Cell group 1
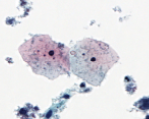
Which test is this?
Gynecologic cytology (Pap test).
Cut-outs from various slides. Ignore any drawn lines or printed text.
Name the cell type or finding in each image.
Superficial squamous cell(s).
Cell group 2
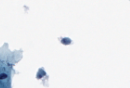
The finding here is Trichomonas vaginalis.
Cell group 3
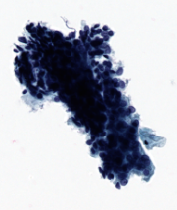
Seen here: high-grade squamous intraepithelial lesion (HSIL) (category: epithelial cell abnormality, squamous).